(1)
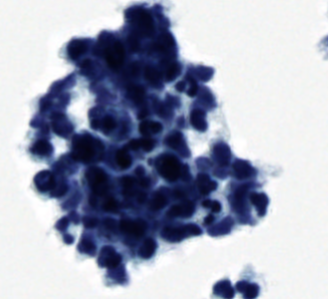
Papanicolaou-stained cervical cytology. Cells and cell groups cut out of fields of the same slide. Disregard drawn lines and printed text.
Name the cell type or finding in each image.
Polymorphonuclear neutrophil(s).
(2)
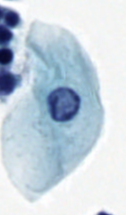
Intermediate squamous cell(s).
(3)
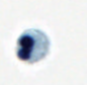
Read as polymorphonuclear neutrophil(s).
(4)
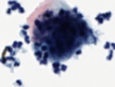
The finding here is polymorphonuclear neutrophil(s).
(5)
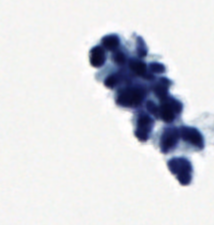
Interpretation: polymorphonuclear neutrophil(s).